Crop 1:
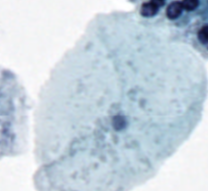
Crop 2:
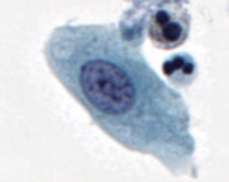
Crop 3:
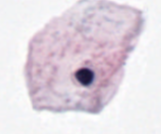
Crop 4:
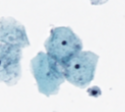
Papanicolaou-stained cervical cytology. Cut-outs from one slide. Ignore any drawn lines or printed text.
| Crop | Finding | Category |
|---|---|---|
| 1 | superficial squamous cell(s) | normal cellular component |
| 2 | squamous metaplasia | non-neoplastic finding |
| 3 | superficial squamous cell(s) | normal cellular component |
| 4 | superficial squamous cell(s) | normal cellular component |